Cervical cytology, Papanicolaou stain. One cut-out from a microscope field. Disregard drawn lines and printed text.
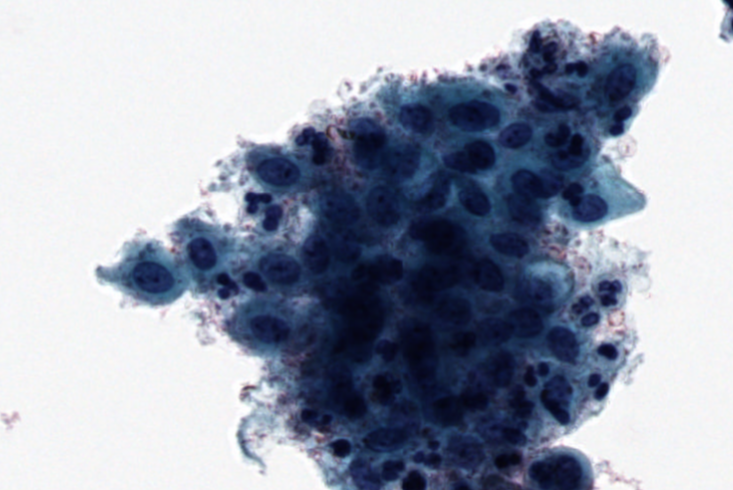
This shows squamous metaplasia.